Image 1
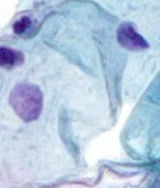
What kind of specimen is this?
Pap test, light microscopy.
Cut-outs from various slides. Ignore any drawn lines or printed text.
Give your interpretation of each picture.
The finding here is intermediate squamous cell(s).
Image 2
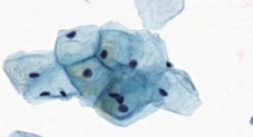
Intermediate squamous cell(s).
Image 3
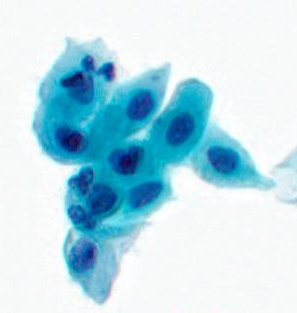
Squamous metaplasia.
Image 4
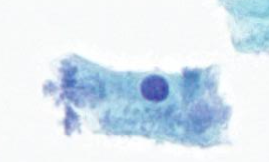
Shift in flora suggestive of bacterial vaginosis.
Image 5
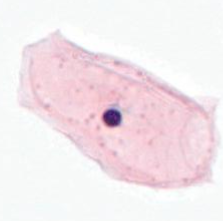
Superficial squamous cell(s).
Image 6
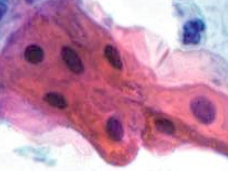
Superficial squamous cell(s). Category: normal cellular component.